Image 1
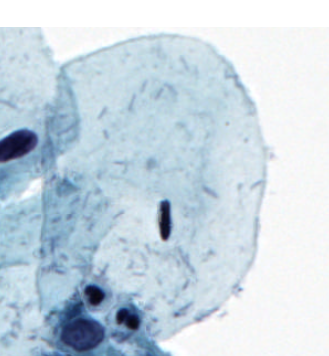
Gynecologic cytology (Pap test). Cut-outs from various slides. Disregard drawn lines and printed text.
Interpretation: superficial squamous cell(s).
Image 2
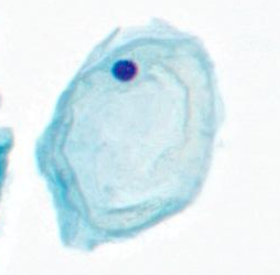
The finding here is superficial squamous cell(s).
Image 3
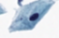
Intermediate squamous cell(s).